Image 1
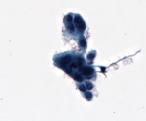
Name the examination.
Pap test, light microscopy.
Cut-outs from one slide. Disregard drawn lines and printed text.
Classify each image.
ASC-H.
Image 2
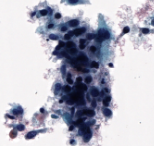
Seen here: squamous cell carcinoma (SCC) (category: epithelial cell abnormality, squamous).
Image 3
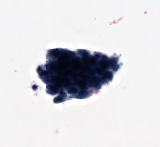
Seen here: ASC-H (category: epithelial cell abnormality, squamous).
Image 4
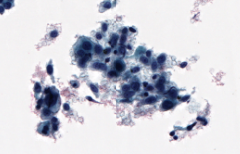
Interpretation: squamous cell carcinoma (SCC).